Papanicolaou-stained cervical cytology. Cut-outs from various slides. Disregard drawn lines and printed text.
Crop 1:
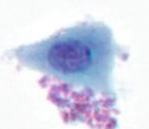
ASC-US. Category: epithelial cell abnormality, squamous.
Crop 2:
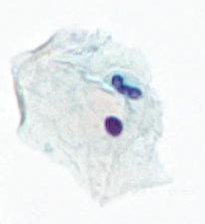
The finding here is superficial squamous cell(s).
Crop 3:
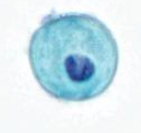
Interpretation: squamous metaplasia.
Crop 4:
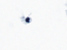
Read as polymorphonuclear neutrophil(s).
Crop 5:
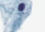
Seen here: intermediate squamous cell(s) (category: normal cellular component).